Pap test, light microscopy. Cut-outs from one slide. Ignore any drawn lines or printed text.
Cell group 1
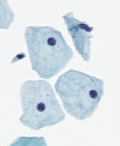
Finding: intermediate squamous cell(s)
Category: normal cellular component
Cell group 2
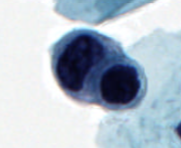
Finding: ASC-H
Category: epithelial cell abnormality, squamous
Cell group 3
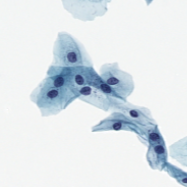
Finding: intermediate squamous cell(s)
Category: normal cellular component
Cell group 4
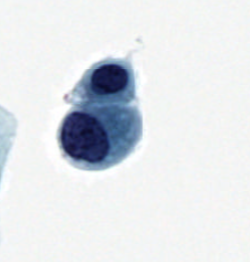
Finding: ASC-H
Category: epithelial cell abnormality, squamous
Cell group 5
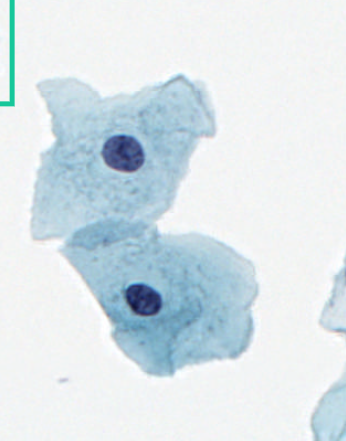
Finding: intermediate squamous cell(s)
Category: normal cellular component